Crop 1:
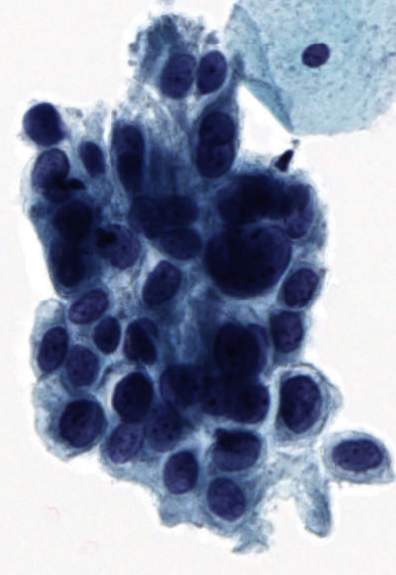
Cervical Pap test under the microscope.
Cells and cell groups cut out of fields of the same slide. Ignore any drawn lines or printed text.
The finding here is HSIL.
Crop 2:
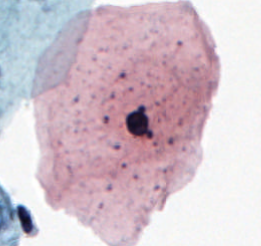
The finding here is superficial squamous cell(s).
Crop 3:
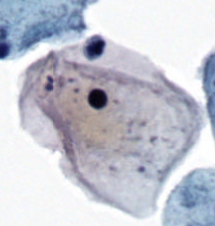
This shows superficial squamous cell(s).